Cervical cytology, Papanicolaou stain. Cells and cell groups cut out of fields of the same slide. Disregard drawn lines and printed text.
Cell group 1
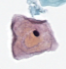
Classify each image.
Superficial squamous cell(s). Category: normal cellular component.
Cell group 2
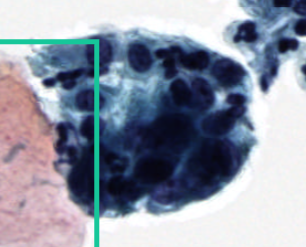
Endocervical cell(s). Category: normal cellular component.
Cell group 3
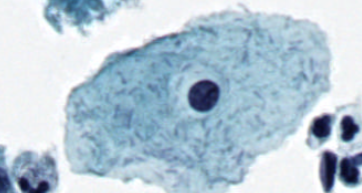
The finding here is intermediate squamous cell(s).
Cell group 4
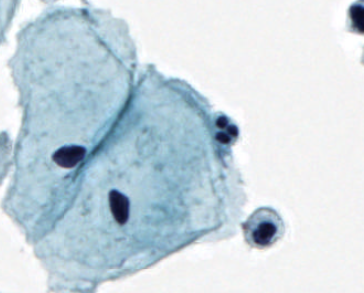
The finding here is intermediate squamous cell(s).
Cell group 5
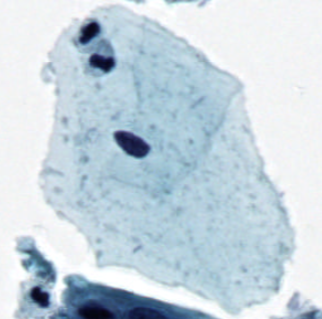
Intermediate squamous cell(s). Category: normal cellular component.